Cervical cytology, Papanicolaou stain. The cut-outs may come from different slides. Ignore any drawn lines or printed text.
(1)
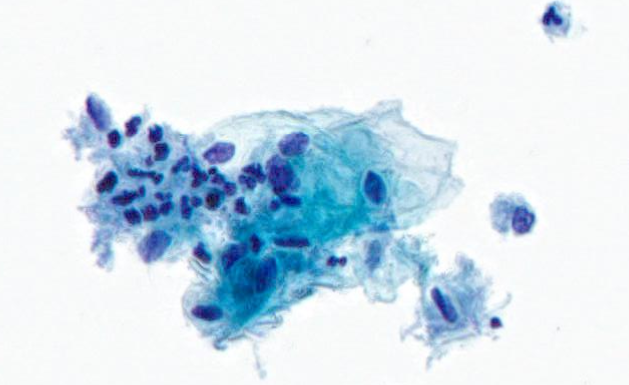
{"finding": "intermediate squamous cell(s)", "category": "normal cellular component"}
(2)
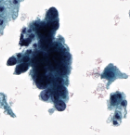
{"finding": "HSIL", "category": "epithelial cell abnormality, squamous"}
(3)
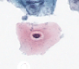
{"finding": "squamous cell(s) with a perinuclear halo"}